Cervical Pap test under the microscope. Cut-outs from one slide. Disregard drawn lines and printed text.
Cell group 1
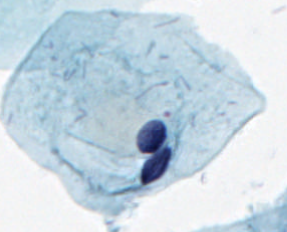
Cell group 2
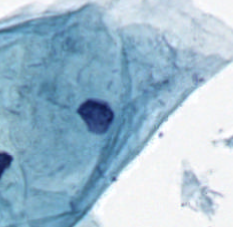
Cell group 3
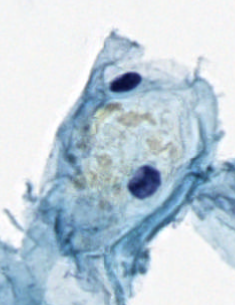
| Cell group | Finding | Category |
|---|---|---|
| 1 | intermediate squamous cell(s) | normal cellular component |
| 2 | intermediate squamous cell(s) | normal cellular component |
| 3 | intermediate squamous cell(s) | normal cellular component |